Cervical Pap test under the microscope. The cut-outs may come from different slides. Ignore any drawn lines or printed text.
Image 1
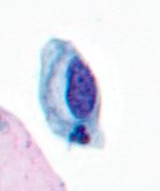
High-grade squamous intraepithelial lesion (HSIL). Category: epithelial cell abnormality, squamous.
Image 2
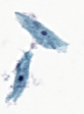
This shows Gardnerella vaginalis.
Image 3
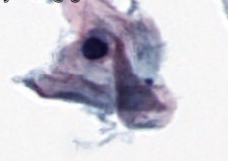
Seen here: superficial squamous cell(s) (category: normal cellular component).
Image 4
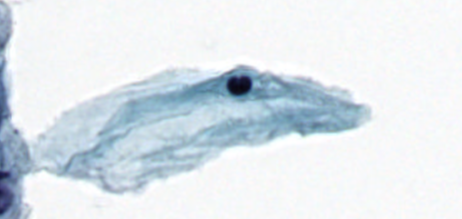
This shows superficial squamous cell(s).